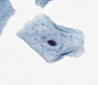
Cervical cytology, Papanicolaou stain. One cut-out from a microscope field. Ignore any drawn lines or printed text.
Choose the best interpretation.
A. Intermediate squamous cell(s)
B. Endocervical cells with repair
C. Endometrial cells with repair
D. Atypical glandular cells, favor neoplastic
A. Intermediate squamous cell(s)